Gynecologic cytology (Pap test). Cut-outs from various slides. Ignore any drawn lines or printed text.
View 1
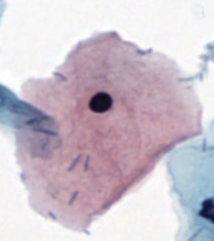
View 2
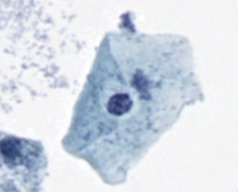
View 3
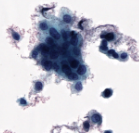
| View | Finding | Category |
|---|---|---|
| 1 | superficial squamous cell(s) | normal cellular component |
| 2 | intermediate squamous cell(s) | normal cellular component |
| 3 | squamous cell carcinoma (SCC) | epithelial cell abnormality, squamous |